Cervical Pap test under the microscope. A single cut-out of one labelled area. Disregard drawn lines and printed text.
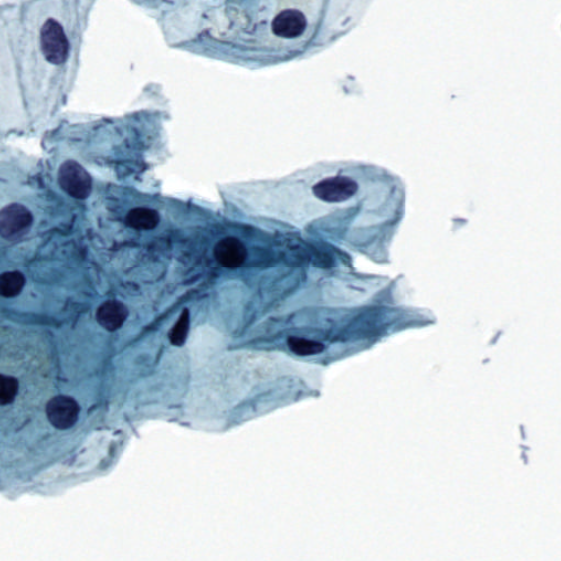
Finding: intermediate squamous cell(s)
Category: normal cellular component